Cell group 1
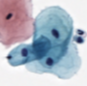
Pap test, light microscopy.
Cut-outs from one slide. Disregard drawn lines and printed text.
Intermediate squamous cell(s).
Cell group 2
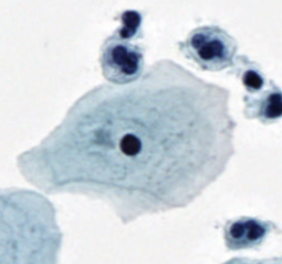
Superficial squamous cell(s).
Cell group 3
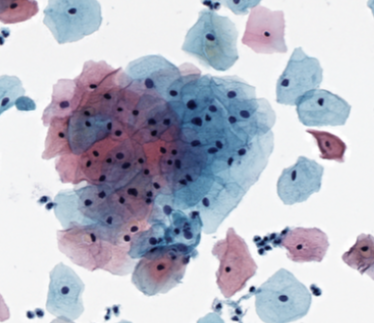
The finding here is intermediate squamous cell(s).
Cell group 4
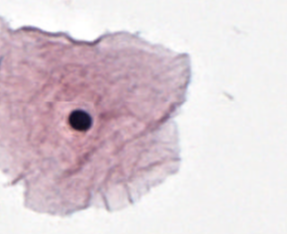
Seen here: superficial squamous cell(s) (category: normal cellular component).
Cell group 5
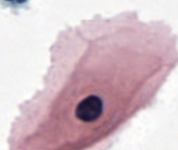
Superficial squamous cell(s).